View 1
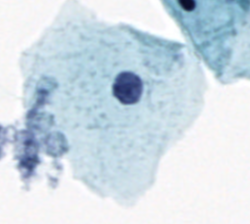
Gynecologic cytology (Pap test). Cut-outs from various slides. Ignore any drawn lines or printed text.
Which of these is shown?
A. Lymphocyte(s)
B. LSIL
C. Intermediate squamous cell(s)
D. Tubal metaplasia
C. Intermediate squamous cell(s)
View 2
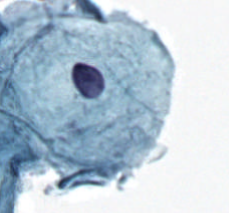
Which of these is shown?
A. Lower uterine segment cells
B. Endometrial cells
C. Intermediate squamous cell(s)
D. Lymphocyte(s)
C. Intermediate squamous cell(s)
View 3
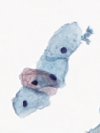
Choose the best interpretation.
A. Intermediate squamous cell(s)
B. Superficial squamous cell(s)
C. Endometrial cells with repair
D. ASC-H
B. Superficial squamous cell(s)